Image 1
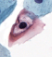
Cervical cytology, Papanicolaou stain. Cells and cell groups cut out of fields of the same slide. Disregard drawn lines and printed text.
Seen here: LSIL (category: epithelial cell abnormality, squamous).
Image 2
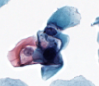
LSIL.
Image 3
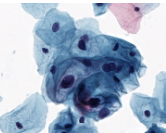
Interpretation: LSIL.
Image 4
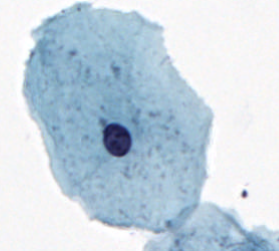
Seen here: intermediate squamous cell(s) (category: normal cellular component).
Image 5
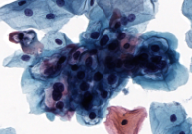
LSIL.
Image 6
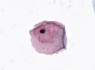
The finding here is superficial squamous cell(s).
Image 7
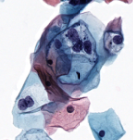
Interpretation: LSIL.
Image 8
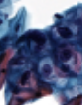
The finding here is LSIL.